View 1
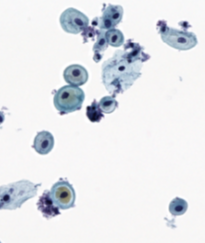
Papanicolaou-stained cervical cytology.
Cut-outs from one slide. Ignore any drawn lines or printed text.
Parabasal cell(s).
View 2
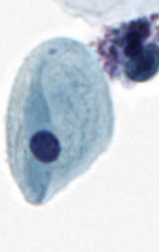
Seen here: parabasal cell(s) (category: normal cellular component).
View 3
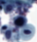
High-grade squamous intraepithelial lesion (HSIL).
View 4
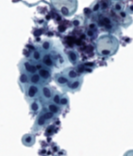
This shows atypical squamous cells, cannot exclude HSIL (ASC-H).
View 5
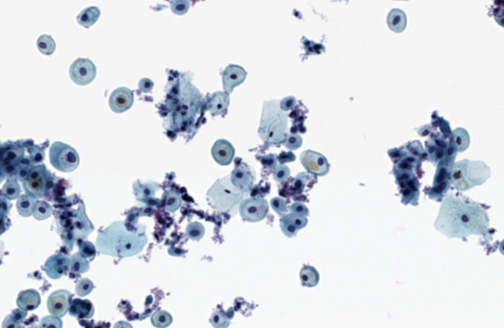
Seen here: parabasal cell(s) (category: normal cellular component).
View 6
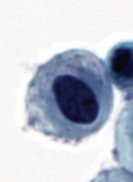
Interpretation: high-grade squamous intraepithelial lesion (HSIL).
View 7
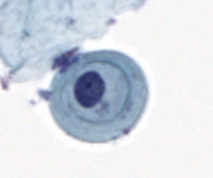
Seen here: parabasal cell(s) (category: normal cellular component).
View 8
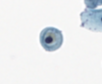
Interpretation: parabasal cell(s).